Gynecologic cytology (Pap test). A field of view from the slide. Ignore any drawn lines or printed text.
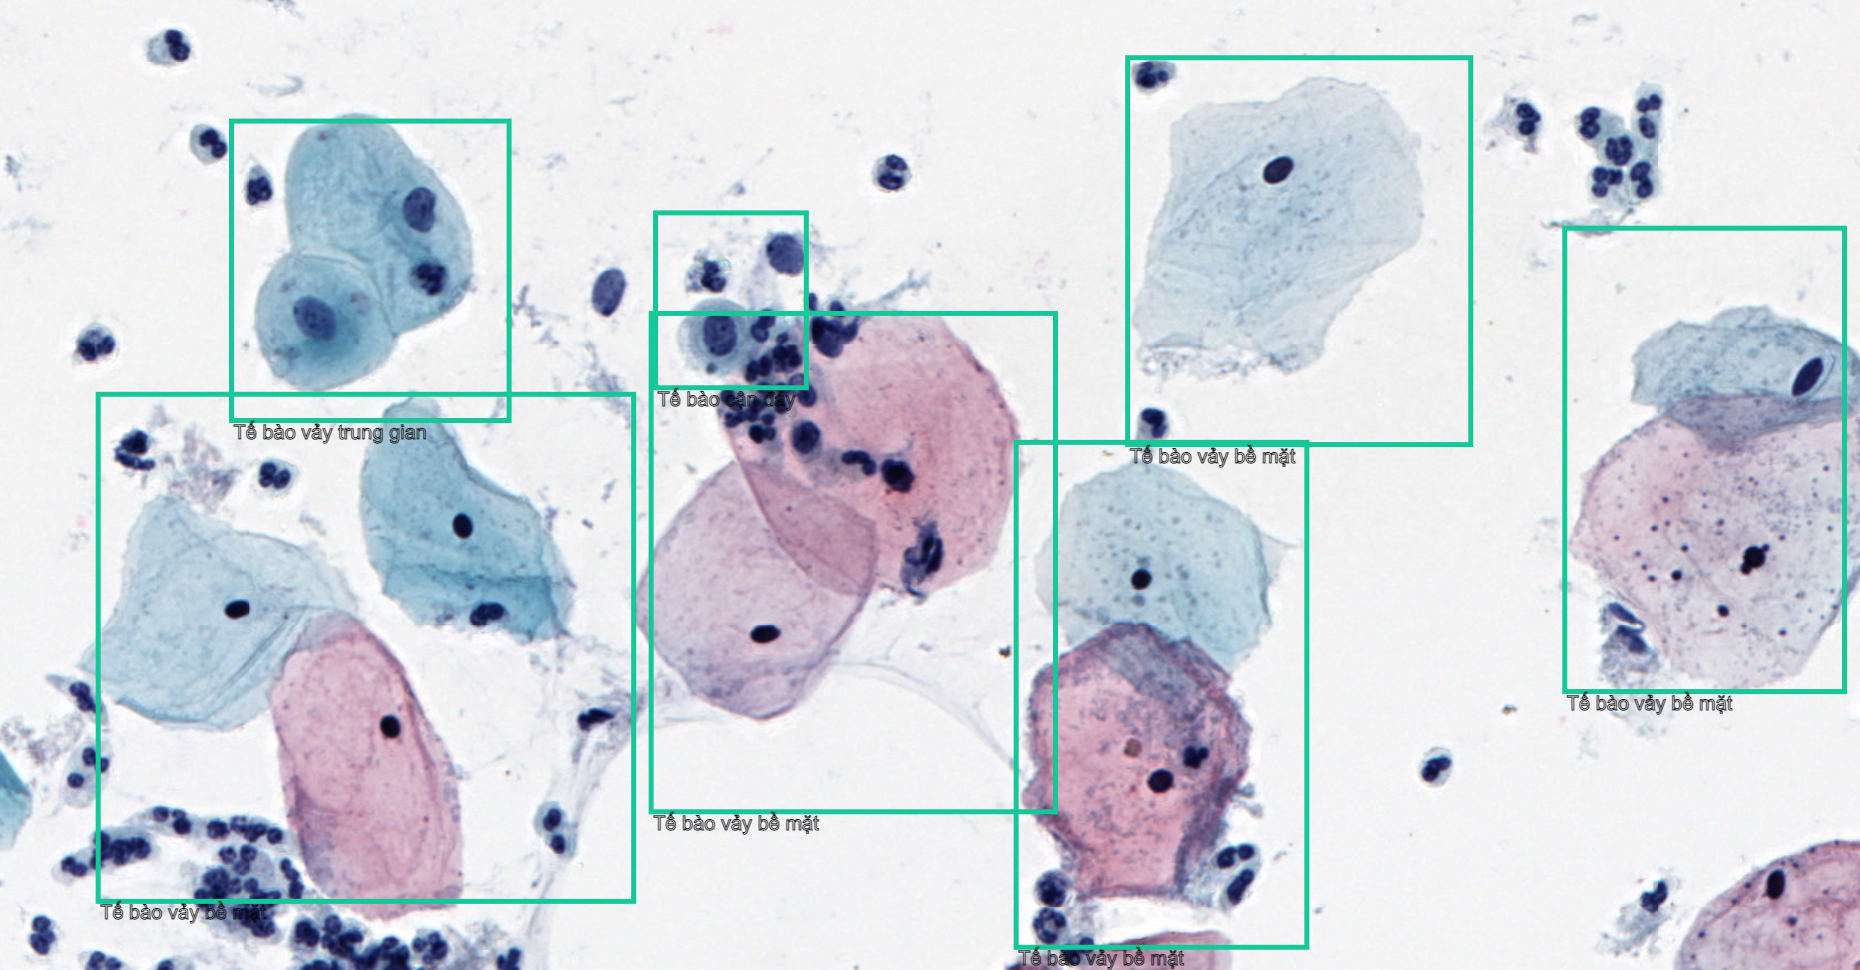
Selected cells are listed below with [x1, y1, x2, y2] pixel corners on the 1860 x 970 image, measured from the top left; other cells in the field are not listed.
- [11, 768, 559, 970]: neutrophil(s)
- [98, 394, 634, 901]: superficial squamous cell(s)
- [232, 121, 509, 421]: intermediate squamous cell(s)
- [817, 49, 953, 246]: neutrophil(s)
- [1016, 442, 1307, 947]: superficial squamous cell(s)
- [1128, 58, 1471, 445]: superficial squamous cell(s)
- [1484, 29, 1676, 222]: neutrophil(s)
- [1565, 228, 1845, 692]: superficial squamous cell(s)